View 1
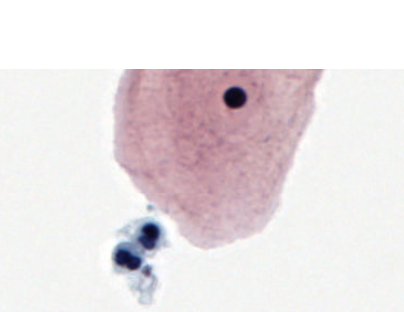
Pap test, light microscopy.
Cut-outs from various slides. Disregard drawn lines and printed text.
Read as superficial squamous cell(s).
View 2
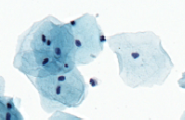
The finding here is intermediate squamous cell(s).